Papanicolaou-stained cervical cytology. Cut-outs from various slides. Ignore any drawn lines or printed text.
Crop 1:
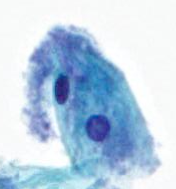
Finding: Gardnerella vaginalis (shift in flora suggestive of bacterial vaginosis)
Category: organism
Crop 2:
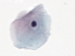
Finding: superficial squamous cell(s)
Category: normal cellular component
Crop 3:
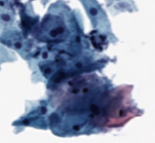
Finding: Gardnerella vaginalis (shift in flora suggestive of bacterial vaginosis)
Category: organism
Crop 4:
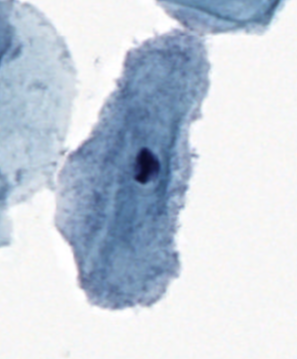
Finding: superficial squamous cell(s)
Category: normal cellular component
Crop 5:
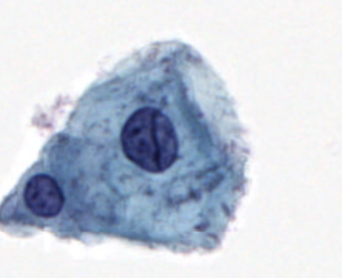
Finding: atypical squamous cells of undetermined significance (ASC-US)
Category: epithelial cell abnormality, squamous